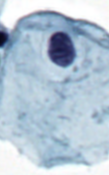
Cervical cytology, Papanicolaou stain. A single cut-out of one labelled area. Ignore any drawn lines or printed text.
Intermediate squamous cell(s). Category: normal cellular component.